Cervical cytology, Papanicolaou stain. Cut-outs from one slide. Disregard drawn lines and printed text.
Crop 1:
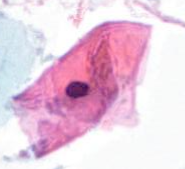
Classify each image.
Superficial squamous cell(s).
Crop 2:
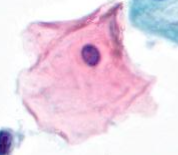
Interpretation: superficial squamous cell(s).
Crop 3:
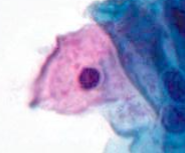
Read as ASC-US.
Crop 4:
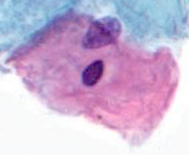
The finding here is ASC-US.